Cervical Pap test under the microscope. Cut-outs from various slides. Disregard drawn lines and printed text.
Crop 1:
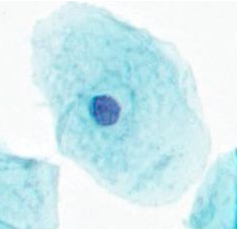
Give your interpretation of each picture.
Intermediate squamous cell(s). Category: normal cellular component.
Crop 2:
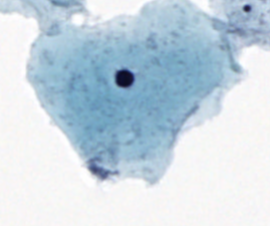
Interpretation: superficial squamous cell(s).
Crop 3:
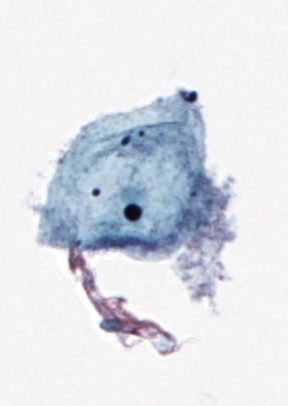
Read as superficial squamous cell(s).
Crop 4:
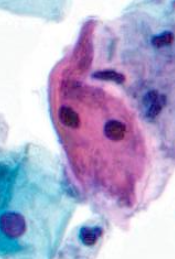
Read as superficial squamous cell(s).
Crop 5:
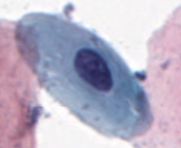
Interpretation: squamous metaplasia.
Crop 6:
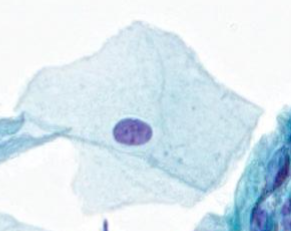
This shows intermediate squamous cell(s).
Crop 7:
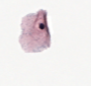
Seen here: superficial squamous cell(s) (category: normal cellular component).
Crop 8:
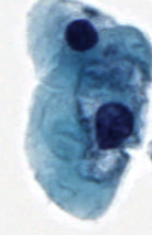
The finding here is atypical squamous cells of undetermined significance (ASC-US).